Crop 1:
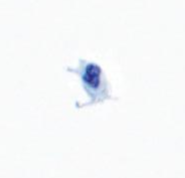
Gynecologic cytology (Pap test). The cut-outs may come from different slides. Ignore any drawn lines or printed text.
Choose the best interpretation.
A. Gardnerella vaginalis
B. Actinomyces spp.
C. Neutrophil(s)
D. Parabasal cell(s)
C. Neutrophil(s)
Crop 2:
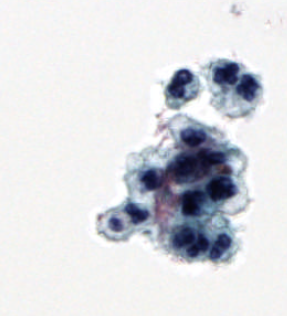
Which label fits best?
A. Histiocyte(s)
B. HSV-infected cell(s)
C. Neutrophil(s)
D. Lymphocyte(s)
C. Neutrophil(s)